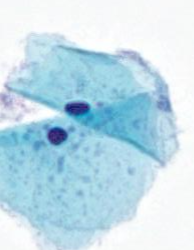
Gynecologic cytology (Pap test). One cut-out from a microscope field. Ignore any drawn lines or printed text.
Superficial squamous cell(s). Category: normal cellular component.